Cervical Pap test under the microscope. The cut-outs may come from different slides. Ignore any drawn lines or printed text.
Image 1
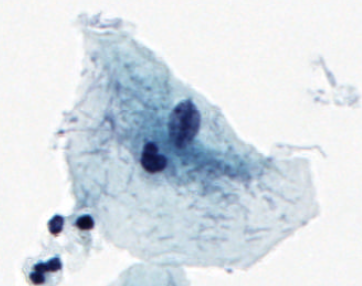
This shows intermediate squamous cell(s).
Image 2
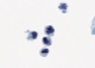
Read as polymorphonuclear neutrophil(s).
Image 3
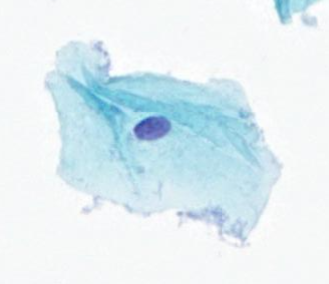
This shows intermediate squamous cell(s).
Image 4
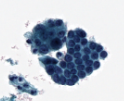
Endocervical glandular cell(s).